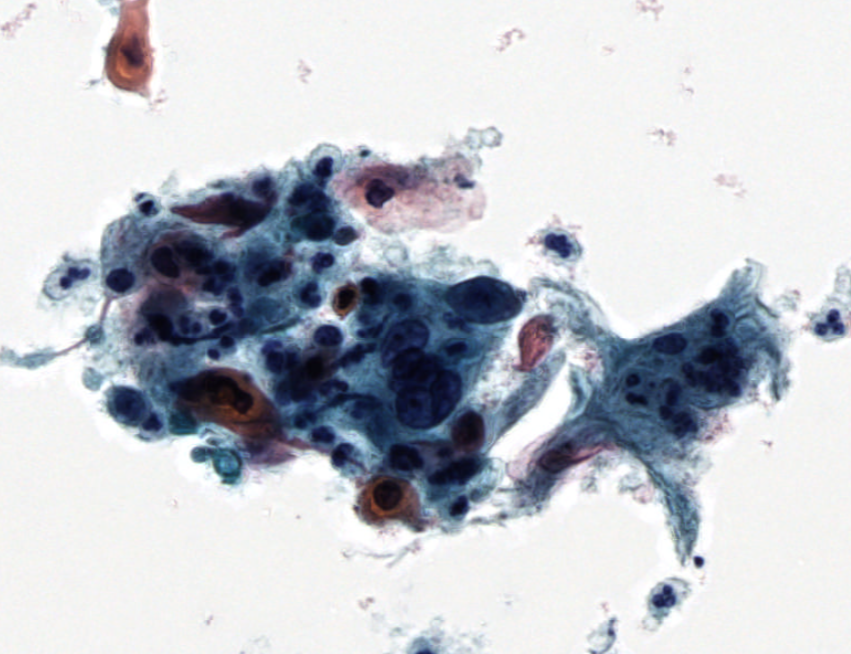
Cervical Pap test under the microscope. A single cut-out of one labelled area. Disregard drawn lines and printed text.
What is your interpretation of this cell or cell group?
This shows high-grade squamous intraepithelial lesion (HSIL).